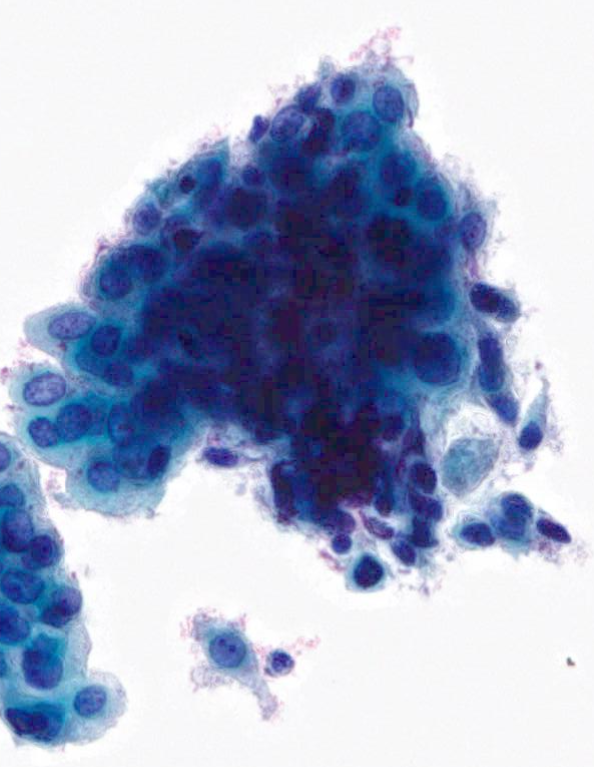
Gynecologic cytology (Pap test).
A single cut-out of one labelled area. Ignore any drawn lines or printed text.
HSIL.